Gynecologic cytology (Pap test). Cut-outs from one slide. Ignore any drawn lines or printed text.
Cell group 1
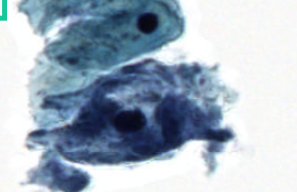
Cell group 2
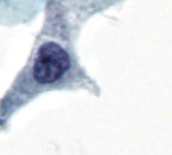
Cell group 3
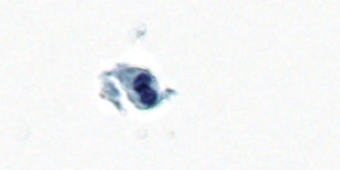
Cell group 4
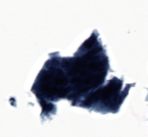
Cell group 1: intermediate squamous cell(s)
Cell group 2: atypical glandular cells, favor neoplastic (AGC-FN)
Cell group 3: neutrophil(s)
Cell group 4: atypical glandular cells, favor neoplastic (AGC-FN)